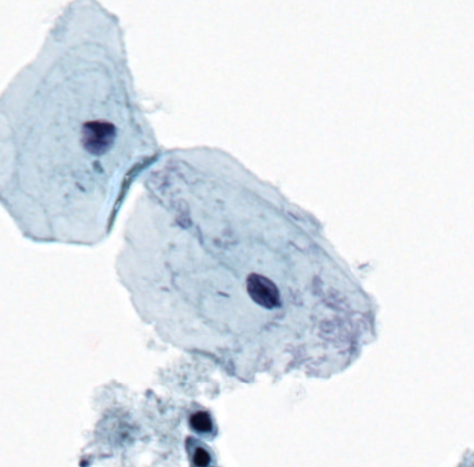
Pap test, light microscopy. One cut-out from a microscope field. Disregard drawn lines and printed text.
This shows superficial squamous cell(s).